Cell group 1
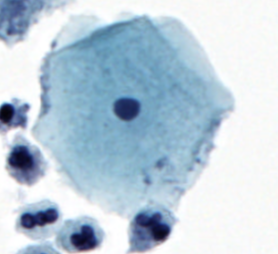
Cervical cytology, Papanicolaou stain.
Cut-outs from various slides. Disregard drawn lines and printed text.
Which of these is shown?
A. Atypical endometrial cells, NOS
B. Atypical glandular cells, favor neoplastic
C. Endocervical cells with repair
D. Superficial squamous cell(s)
D. Superficial squamous cell(s)
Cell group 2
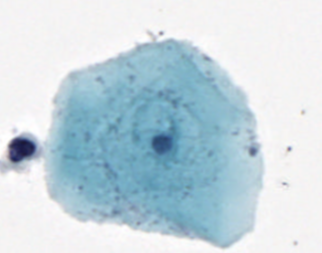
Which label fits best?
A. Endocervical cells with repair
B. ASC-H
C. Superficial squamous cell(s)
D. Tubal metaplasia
C. Superficial squamous cell(s)